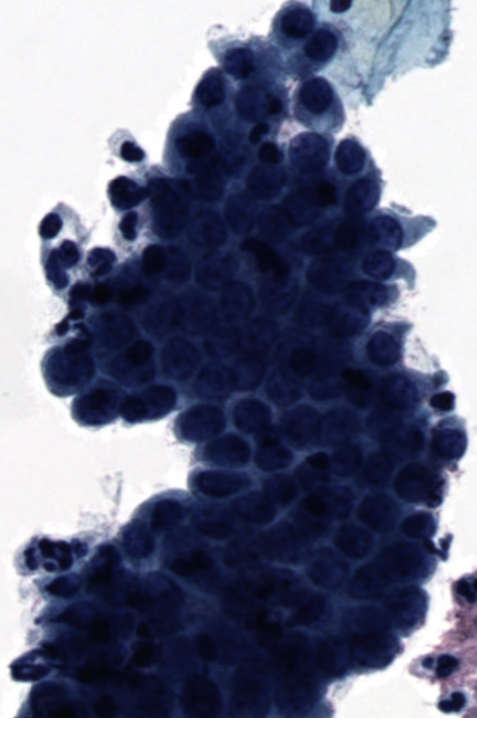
Gynecologic cytology (Pap test).
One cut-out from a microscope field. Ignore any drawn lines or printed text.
Endocervical cell(s). Category: normal cellular component.